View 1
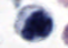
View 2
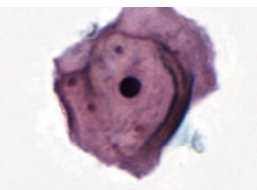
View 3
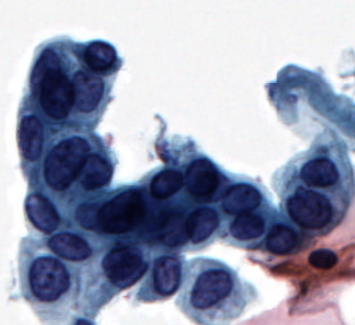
Gynecologic cytology (Pap test).
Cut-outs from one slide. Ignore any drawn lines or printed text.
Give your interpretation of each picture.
View 1: polymorphonuclear neutrophil(s)
View 2: superficial squamous cell(s)
View 3: HSIL